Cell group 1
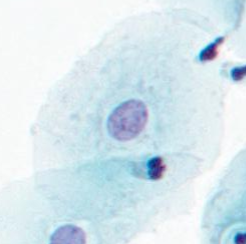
Cervical Pap test under the microscope.
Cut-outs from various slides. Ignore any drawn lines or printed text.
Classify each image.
Intermediate squamous cell(s).
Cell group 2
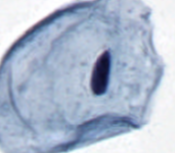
Interpretation: superficial squamous cell(s).
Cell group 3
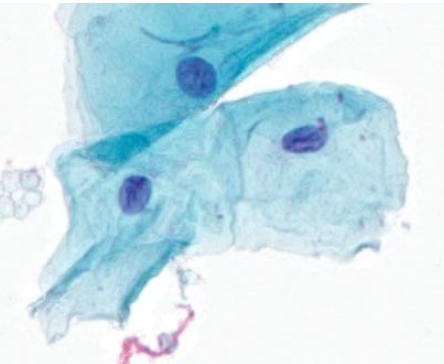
Intermediate squamous cell(s).